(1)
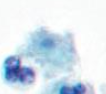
Papanicolaou-stained cervical cytology.
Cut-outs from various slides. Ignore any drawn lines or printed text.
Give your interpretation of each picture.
Read as Trichomonas vaginalis.
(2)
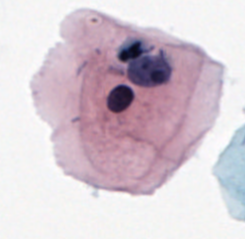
Seen here: superficial squamous cell(s) (category: normal cellular component).
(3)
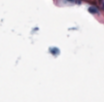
The finding here is Trichomonas vaginalis.
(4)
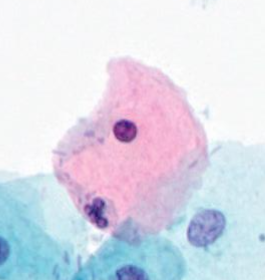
Interpretation: superficial squamous cell(s).
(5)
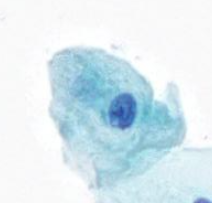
The finding here is atypical squamous cells of undetermined significance (ASC-US).
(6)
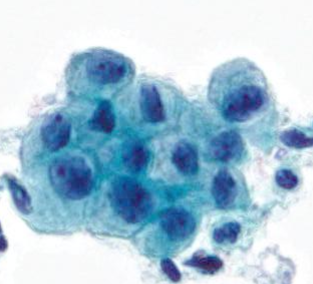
Interpretation: ASC-H.
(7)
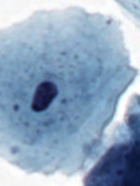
Superficial squamous cell(s). Category: normal cellular component.
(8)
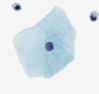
Seen here: intermediate squamous cell(s) (category: normal cellular component).